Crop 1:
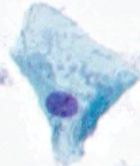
Pap test, light microscopy.
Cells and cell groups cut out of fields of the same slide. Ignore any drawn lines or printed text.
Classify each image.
Intermediate squamous cell(s).
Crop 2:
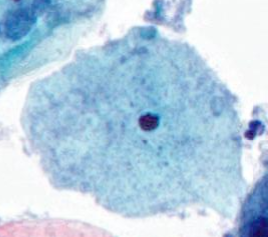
Shift in flora suggestive of bacterial vaginosis. Category: organism.
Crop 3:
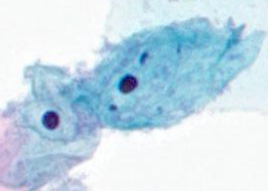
Interpretation: superficial squamous cell(s).